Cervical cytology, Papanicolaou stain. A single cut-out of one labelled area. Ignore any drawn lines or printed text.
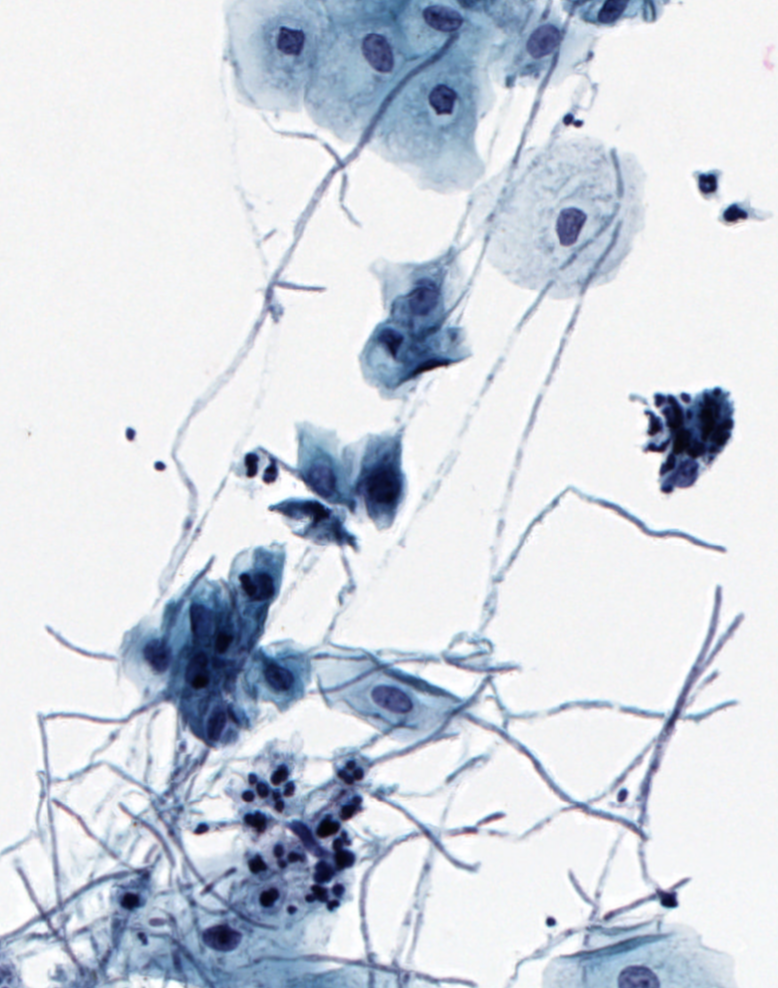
Finding: fungal organisms morphologically consistent with Candida spp.
Category: organism